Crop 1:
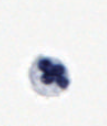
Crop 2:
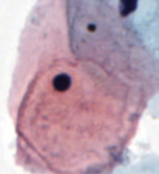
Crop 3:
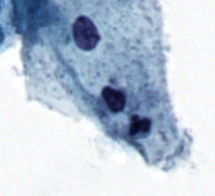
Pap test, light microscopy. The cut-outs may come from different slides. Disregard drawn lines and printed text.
Crop 1: neutrophil(s)
Crop 2: superficial squamous cell(s)
Crop 3: intermediate squamous cell(s)